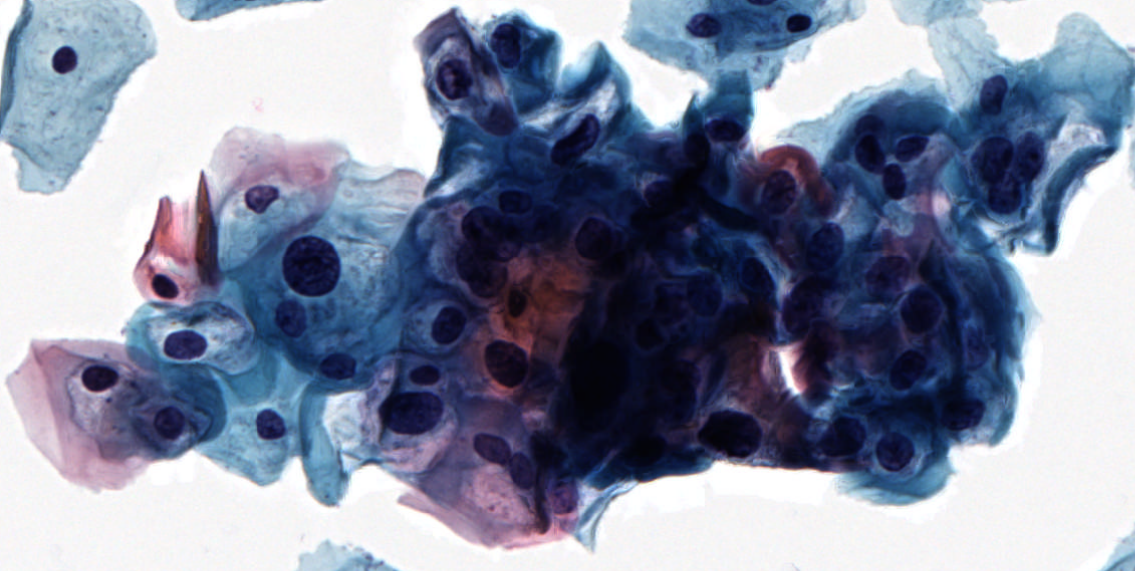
Cervical Pap test under the microscope.
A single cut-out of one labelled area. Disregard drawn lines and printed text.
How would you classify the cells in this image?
Seen here: low-grade squamous intraepithelial lesion (LSIL) (category: epithelial cell abnormality, squamous).